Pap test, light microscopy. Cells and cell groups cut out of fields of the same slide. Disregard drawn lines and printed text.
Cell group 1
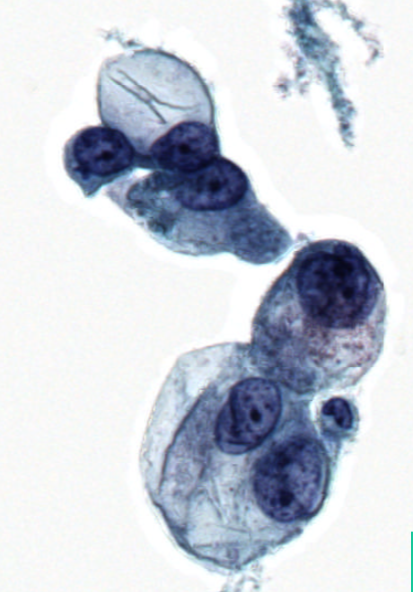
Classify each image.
Read as atypical glandular cells, favor neoplastic.
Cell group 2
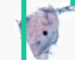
Interpretation: Gardnerella vaginalis.
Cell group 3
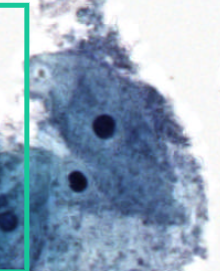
Gardnerella vaginalis. Category: organism.